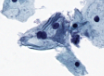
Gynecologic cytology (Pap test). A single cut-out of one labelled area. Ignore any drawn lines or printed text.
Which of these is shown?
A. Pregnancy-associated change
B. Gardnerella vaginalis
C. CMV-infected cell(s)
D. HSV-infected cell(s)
B. Gardnerella vaginalis